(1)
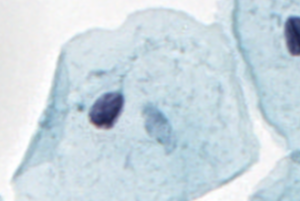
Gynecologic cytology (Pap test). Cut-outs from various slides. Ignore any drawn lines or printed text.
This shows intermediate squamous cell(s).
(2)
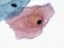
Superficial squamous cell(s).
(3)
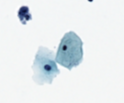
Intermediate squamous cell(s). Category: normal cellular component.
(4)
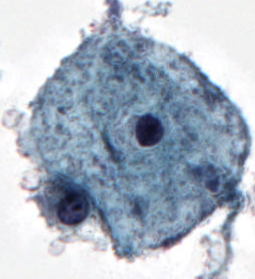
Superficial squamous cell(s). Category: normal cellular component.